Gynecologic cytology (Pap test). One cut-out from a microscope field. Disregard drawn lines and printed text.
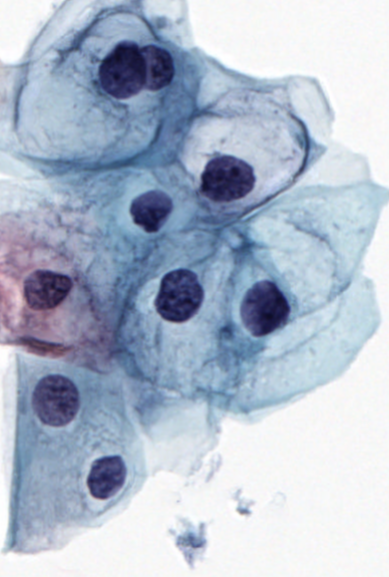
The finding here is ASC-US.